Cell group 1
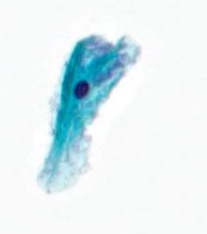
Cervical Pap test under the microscope.
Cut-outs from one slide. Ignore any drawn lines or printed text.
Superficial squamous cell(s). Category: normal cellular component.
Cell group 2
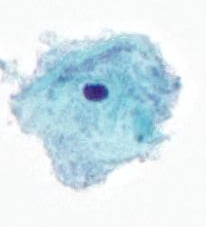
Intermediate squamous cell(s).
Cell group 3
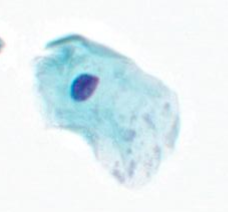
Intermediate squamous cell(s).
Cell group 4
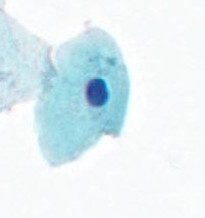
Intermediate squamous cell(s). Category: normal cellular component.
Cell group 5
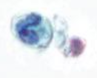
The finding here is polymorphonuclear neutrophil(s).